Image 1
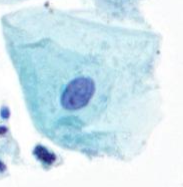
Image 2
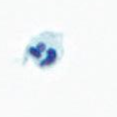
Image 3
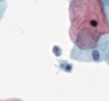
Pap test, light microscopy.
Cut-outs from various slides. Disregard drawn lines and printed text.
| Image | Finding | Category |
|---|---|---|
| 1 | intermediate squamous cell(s) | normal cellular component |
| 2 | polymorphonuclear neutrophil(s) | - |
| 3 | Trichomonas vaginalis | organism |